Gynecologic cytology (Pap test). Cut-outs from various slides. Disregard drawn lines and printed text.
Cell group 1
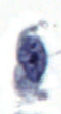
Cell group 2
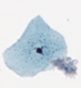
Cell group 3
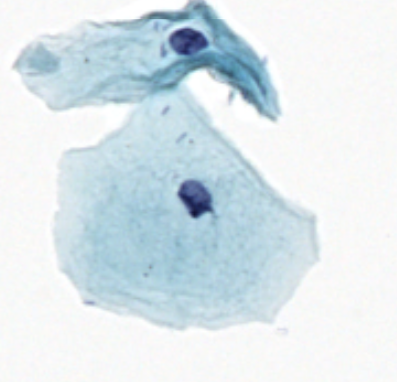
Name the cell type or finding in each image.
Cell group 1: endocervical glandular cell(s)
Cell group 2: superficial squamous cell(s)
Cell group 3: superficial squamous cell(s)